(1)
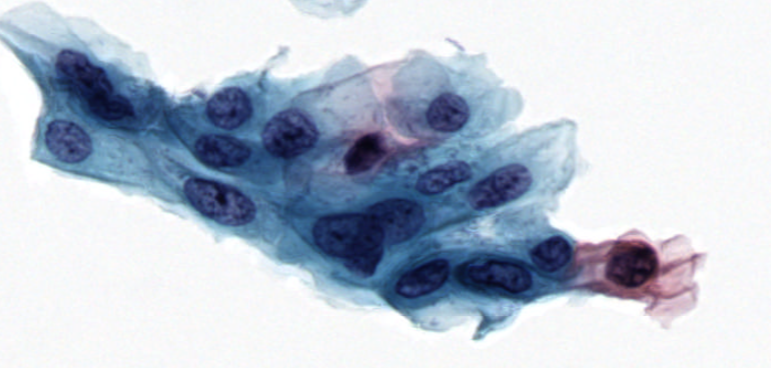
Papanicolaou-stained cervical cytology.
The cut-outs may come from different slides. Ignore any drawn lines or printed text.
Read as low-grade squamous intraepithelial lesion (LSIL).
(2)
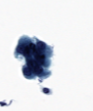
Squamous metaplasia. Category: non-neoplastic finding.
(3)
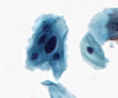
ASC-H.
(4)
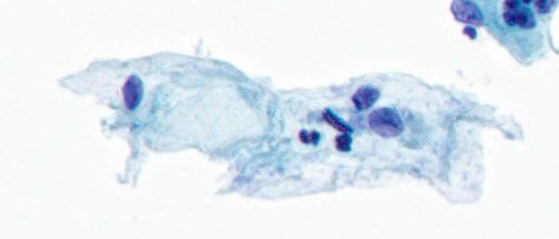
Seen here: intermediate squamous cell(s) (category: normal cellular component).
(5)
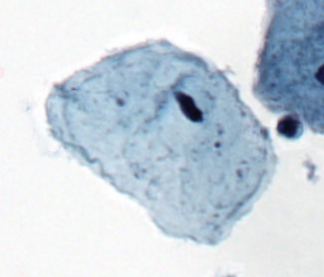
Interpretation: superficial squamous cell(s).
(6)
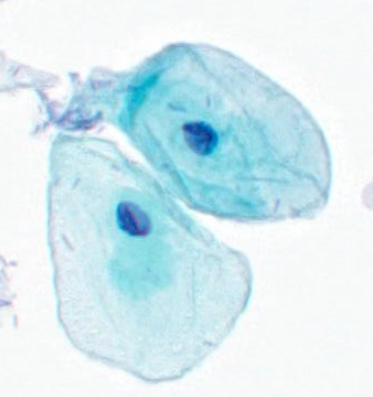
This shows intermediate squamous cell(s).
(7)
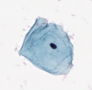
Interpretation: intermediate squamous cell(s).
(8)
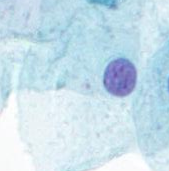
Seen here: intermediate squamous cell(s) (category: normal cellular component).